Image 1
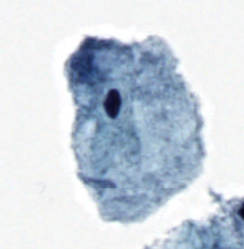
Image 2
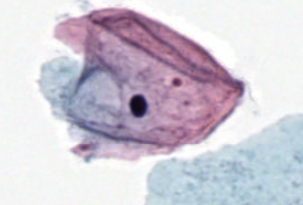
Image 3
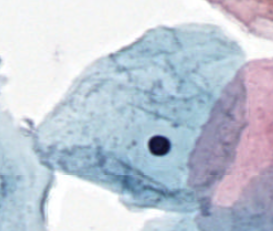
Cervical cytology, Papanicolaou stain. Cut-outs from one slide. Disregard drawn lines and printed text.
Image 1: superficial squamous cell(s)
Image 2: superficial squamous cell(s)
Image 3: superficial squamous cell(s)